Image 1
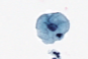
Cervical Pap test under the microscope.
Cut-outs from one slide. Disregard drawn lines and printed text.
Seen here: parabasal cell(s) (category: normal cellular component).
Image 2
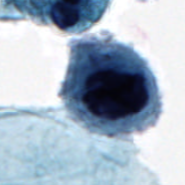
Atypical squamous cells, cannot exclude HSIL (ASC-H). Category: epithelial cell abnormality, squamous.
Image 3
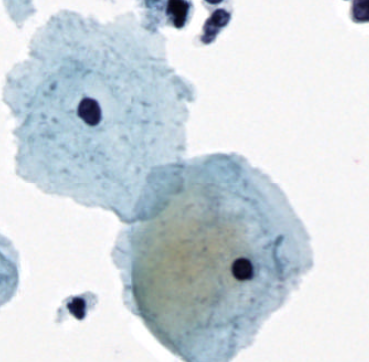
The finding here is superficial squamous cell(s).
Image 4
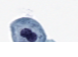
ASC-US. Category: epithelial cell abnormality, squamous.
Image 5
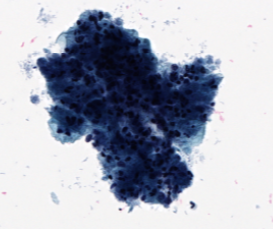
Atypical squamous cells, cannot exclude HSIL (ASC-H). Category: epithelial cell abnormality, squamous.
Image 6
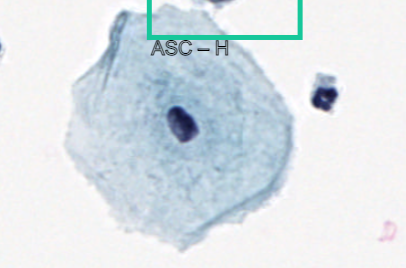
Seen here: intermediate squamous cell(s) (category: normal cellular component).